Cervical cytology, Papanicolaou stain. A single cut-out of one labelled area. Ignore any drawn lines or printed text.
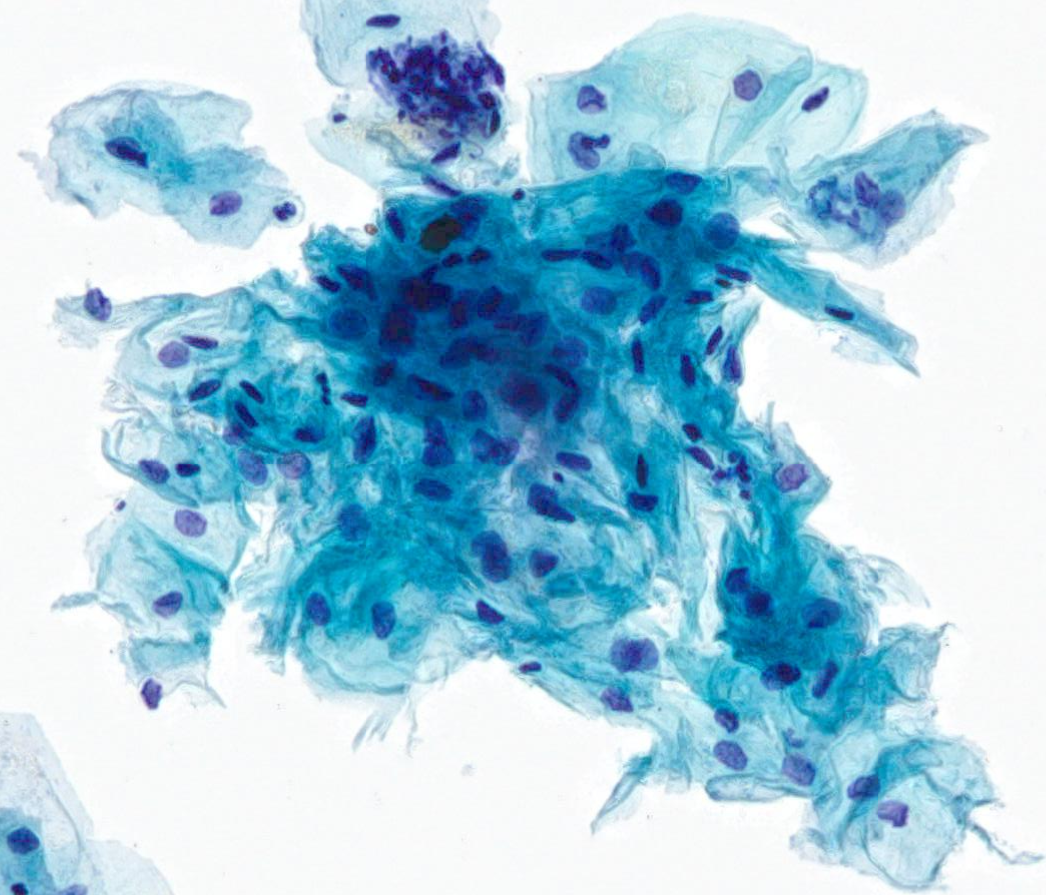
Finding: intermediate squamous cell(s)
Category: normal cellular component